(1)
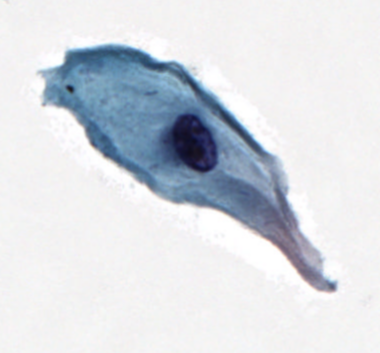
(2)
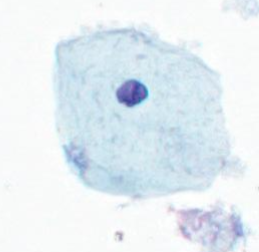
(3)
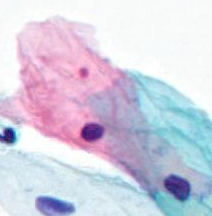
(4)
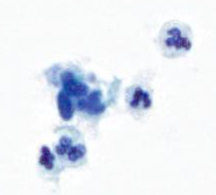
Cervical Pap test under the microscope.
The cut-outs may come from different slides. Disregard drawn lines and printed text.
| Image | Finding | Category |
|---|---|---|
| 1 | intermediate squamous cell(s) | normal cellular component |
| 2 | intermediate squamous cell(s) | normal cellular component |
| 3 | superficial squamous cell(s) | normal cellular component |
| 4 | polymorphonuclear neutrophil(s) | - |